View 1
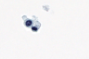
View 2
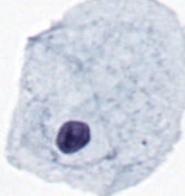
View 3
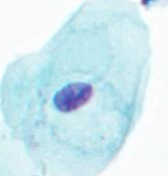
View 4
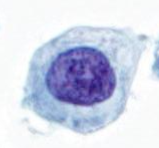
Cervical Pap test under the microscope.
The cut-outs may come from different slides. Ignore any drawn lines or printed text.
View 1: polymorphonuclear neutrophil(s)
View 2: intermediate squamous cell(s)
View 3: intermediate squamous cell(s)
View 4: high-grade squamous intraepithelial lesion (HSIL)